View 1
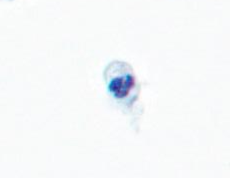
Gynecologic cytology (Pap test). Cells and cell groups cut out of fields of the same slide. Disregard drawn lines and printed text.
Read as neutrophil(s).
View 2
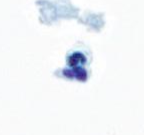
Read as neutrophil(s).
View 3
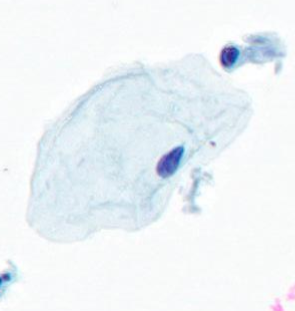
Seen here: superficial squamous cell(s) (category: normal cellular component).
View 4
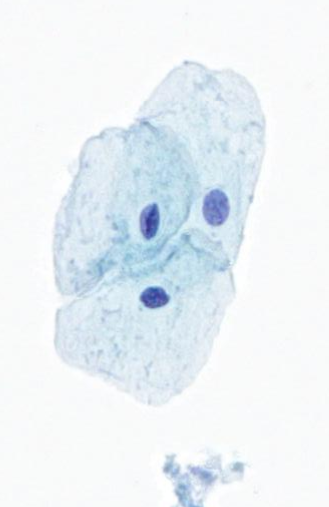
Intermediate squamous cell(s). Category: normal cellular component.
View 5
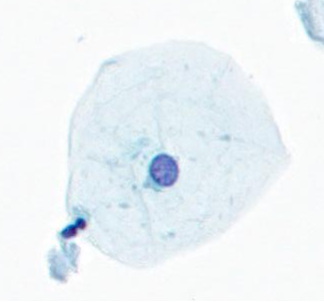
Read as intermediate squamous cell(s).